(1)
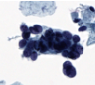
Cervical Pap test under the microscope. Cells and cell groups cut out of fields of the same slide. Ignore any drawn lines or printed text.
Read as high-grade squamous intraepithelial lesion (HSIL).
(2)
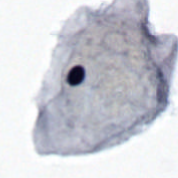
Superficial squamous cell(s).
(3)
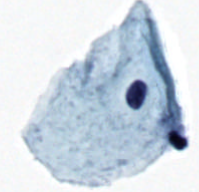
Interpretation: superficial squamous cell(s).
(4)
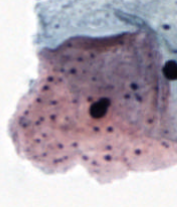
This shows superficial squamous cell(s).